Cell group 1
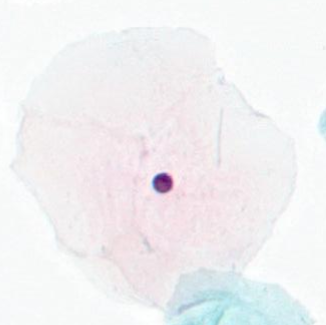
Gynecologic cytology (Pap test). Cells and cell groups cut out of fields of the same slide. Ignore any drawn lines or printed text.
Finding: superficial squamous cell(s)
Category: normal cellular component
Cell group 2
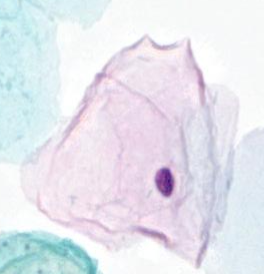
Finding: superficial squamous cell(s)
Category: normal cellular component
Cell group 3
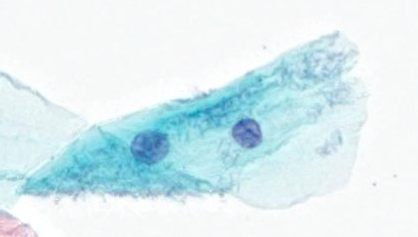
Finding: intermediate squamous cell(s)
Category: normal cellular component